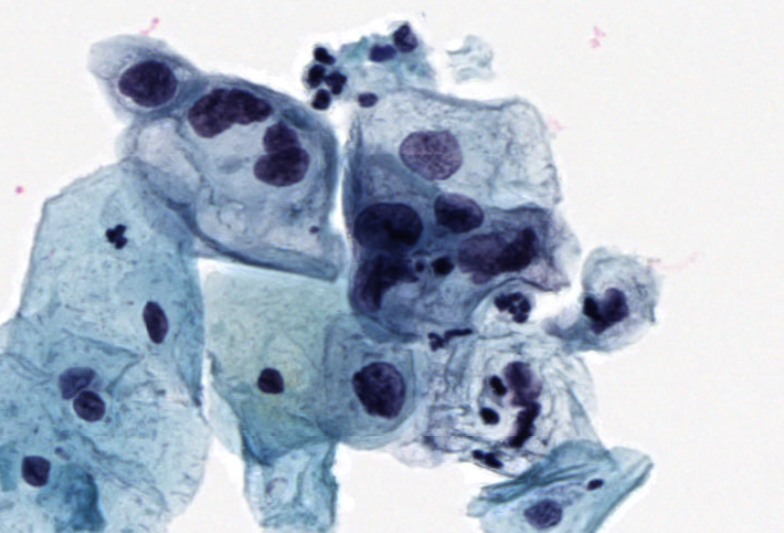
Gynecologic cytology (Pap test).
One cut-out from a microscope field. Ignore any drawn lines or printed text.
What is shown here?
Read as LSIL.